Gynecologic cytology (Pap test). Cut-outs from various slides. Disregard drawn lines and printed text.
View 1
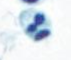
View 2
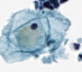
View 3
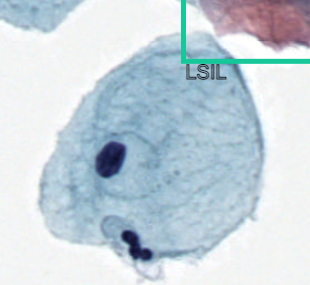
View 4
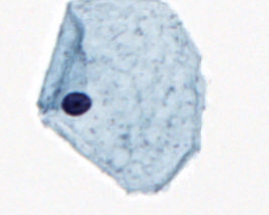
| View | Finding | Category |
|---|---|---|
| 1 | polymorphonuclear neutrophil(s) | - |
| 2 | intermediate squamous cell(s) | normal cellular component |
| 3 | intermediate squamous cell(s) | normal cellular component |
| 4 | intermediate squamous cell(s) | normal cellular component |